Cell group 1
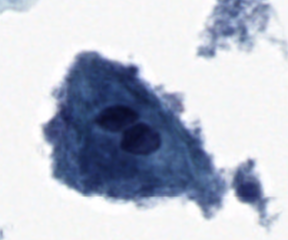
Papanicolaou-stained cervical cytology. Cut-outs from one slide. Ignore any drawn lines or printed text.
Gardnerella vaginalis (shift in flora suggestive of bacterial vaginosis). Category: organism.
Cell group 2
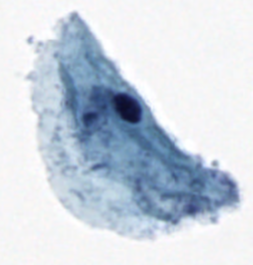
This shows superficial squamous cell(s).
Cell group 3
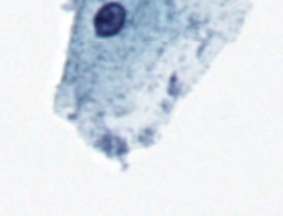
The finding here is Gardnerella vaginalis (shift in flora suggestive of bacterial vaginosis).
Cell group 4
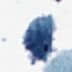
Read as Gardnerella vaginalis (shift in flora suggestive of bacterial vaginosis).
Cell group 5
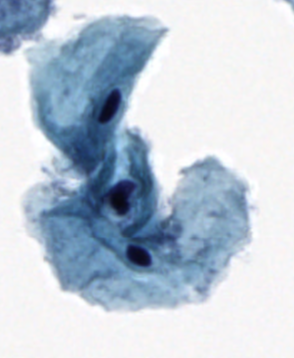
Superficial squamous cell(s).